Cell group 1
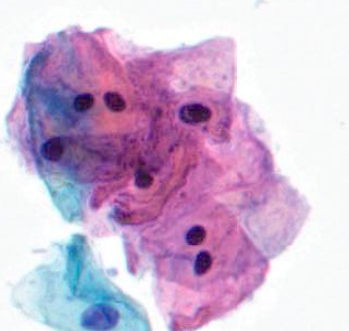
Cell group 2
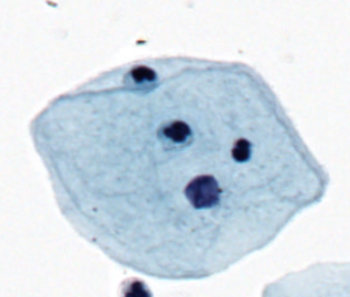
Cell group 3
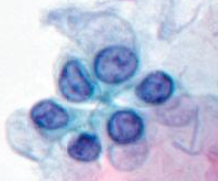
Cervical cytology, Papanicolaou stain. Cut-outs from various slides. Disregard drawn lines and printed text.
Cell group 1: superficial squamous cell(s)
Cell group 2: intermediate squamous cell(s)
Cell group 3: endocervical glandular cell(s)